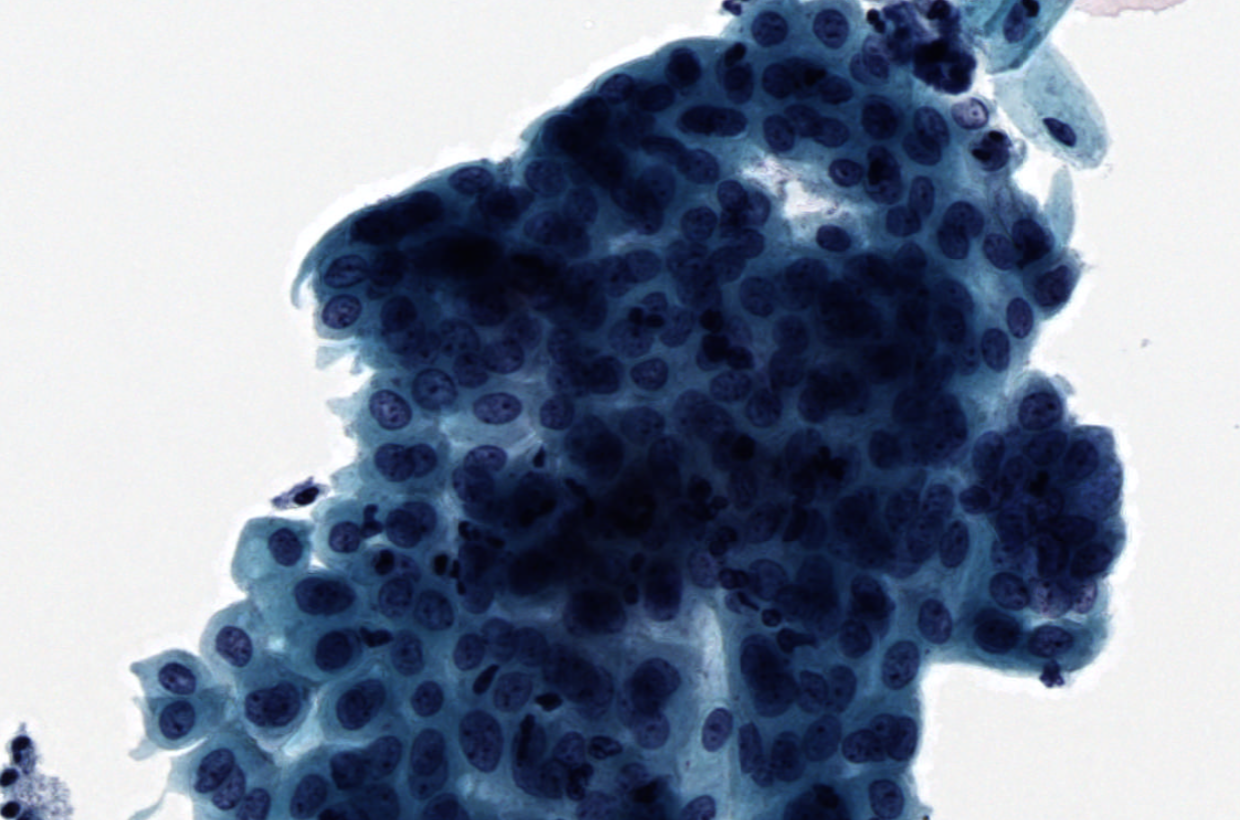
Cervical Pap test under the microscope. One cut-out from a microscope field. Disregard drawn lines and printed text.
Finding: squamous metaplasia
Category: non-neoplastic finding